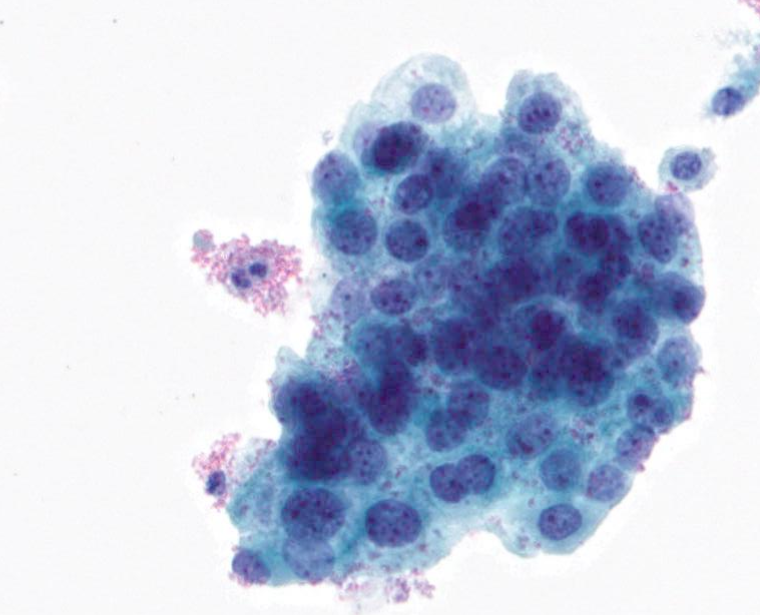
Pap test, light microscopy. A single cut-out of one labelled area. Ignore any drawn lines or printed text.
Squamous metaplasia.